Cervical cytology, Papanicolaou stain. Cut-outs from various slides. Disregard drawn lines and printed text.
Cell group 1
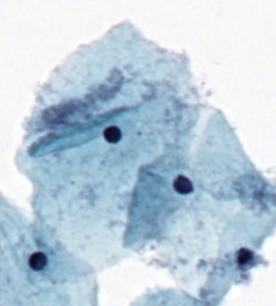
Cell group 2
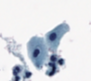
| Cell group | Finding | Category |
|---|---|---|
| 1 | superficial squamous cell(s) | normal cellular component |
| 2 | intermediate squamous cell(s) | normal cellular component |